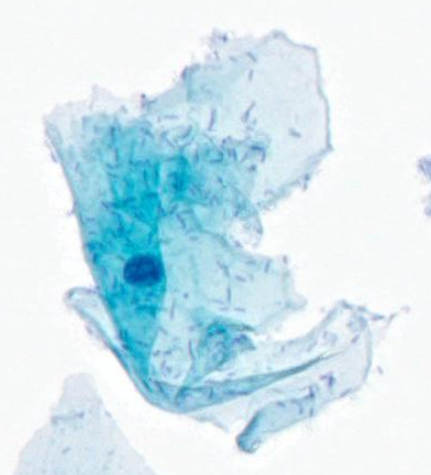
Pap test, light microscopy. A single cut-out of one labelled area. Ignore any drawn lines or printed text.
{"finding": "intermediate squamous cell(s)", "category": "normal cellular component"}